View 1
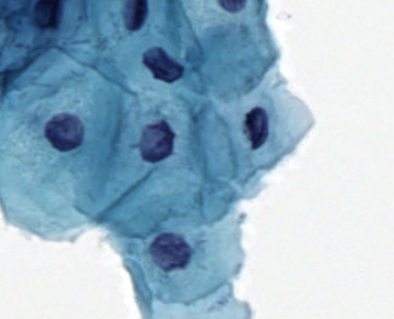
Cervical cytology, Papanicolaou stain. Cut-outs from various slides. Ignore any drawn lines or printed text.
The finding here is intermediate squamous cell(s).
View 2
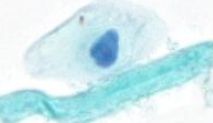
Squamous metaplasia.
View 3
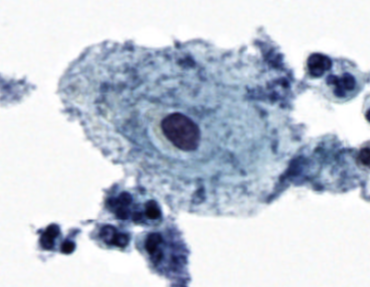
Interpretation: Gardnerella vaginalis (shift in flora suggestive of bacterial vaginosis).
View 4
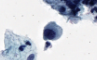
Atypical glandular cells, favor neoplastic (AGC-FN).
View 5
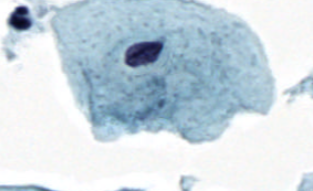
Intermediate squamous cell(s). Category: normal cellular component.
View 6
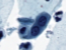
Seen here: squamous metaplasia (category: non-neoplastic finding).
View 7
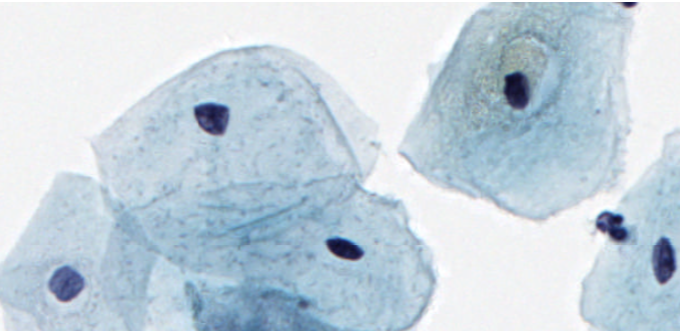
Intermediate squamous cell(s). Category: normal cellular component.
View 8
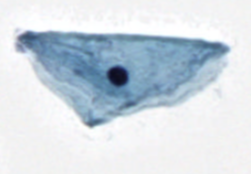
The finding here is superficial squamous cell(s).